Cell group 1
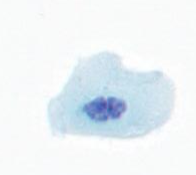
Pap test, light microscopy.
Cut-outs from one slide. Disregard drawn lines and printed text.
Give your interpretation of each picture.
This shows intermediate squamous cell(s).
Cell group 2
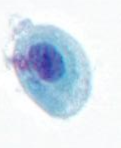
Squamous metaplasia. Category: non-neoplastic finding.
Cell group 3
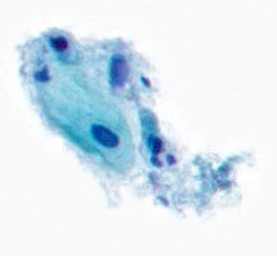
Shift in flora suggestive of bacterial vaginosis. Category: organism.
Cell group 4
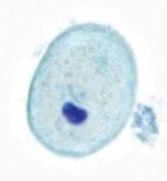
Seen here: superficial squamous cell(s) (category: normal cellular component).
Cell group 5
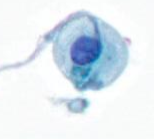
The finding here is parabasal cell(s).
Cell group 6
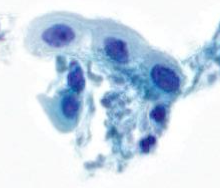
Read as squamous metaplasia.